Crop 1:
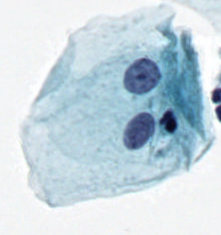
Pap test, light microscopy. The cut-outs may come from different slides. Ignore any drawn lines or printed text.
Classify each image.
Intermediate squamous cell(s). Category: normal cellular component.
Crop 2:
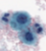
The finding here is parabasal cell(s).
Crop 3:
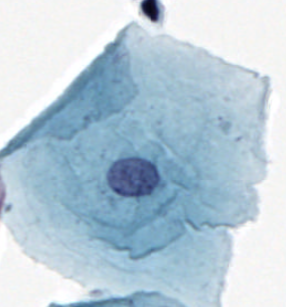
Interpretation: intermediate squamous cell(s).